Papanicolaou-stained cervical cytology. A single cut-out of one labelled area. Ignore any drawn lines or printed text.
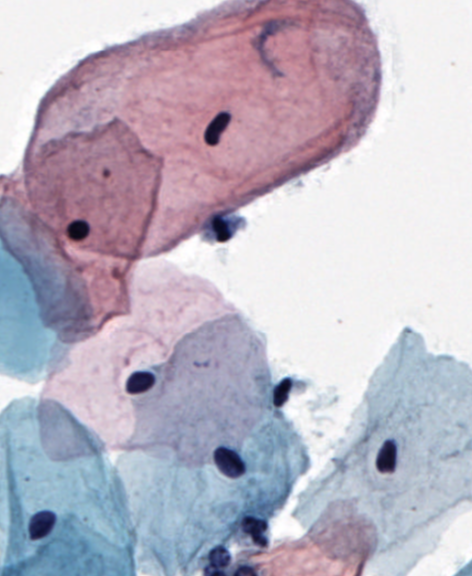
Interpretation: superficial squamous cell(s).